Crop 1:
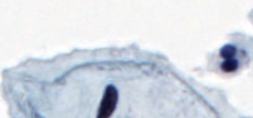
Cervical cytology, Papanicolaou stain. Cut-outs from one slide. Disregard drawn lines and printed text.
{"finding": "superficial squamous cell(s)", "category": "normal cellular component"}
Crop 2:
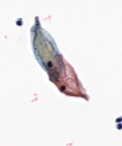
{"finding": "superficial squamous cell(s)", "category": "normal cellular component"}
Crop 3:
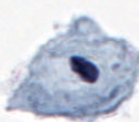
{"finding": "superficial squamous cell(s)", "category": "normal cellular component"}
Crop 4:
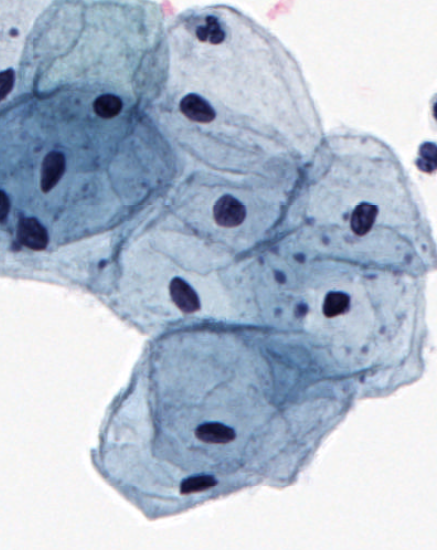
{"finding": "intermediate squamous cell(s)", "category": "normal cellular component"}
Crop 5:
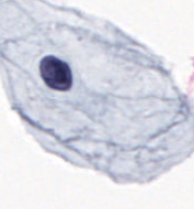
{"finding": "intermediate squamous cell(s)", "category": "normal cellular component"}
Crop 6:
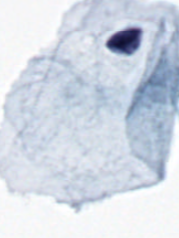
{"finding": "intermediate squamous cell(s)", "category": "normal cellular component"}